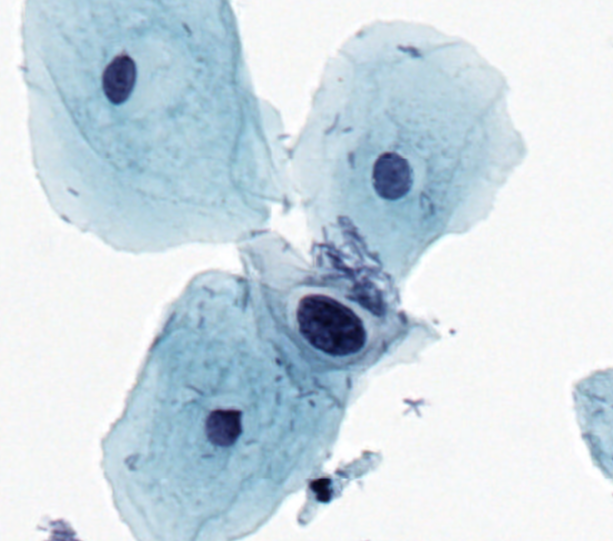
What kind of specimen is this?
Cervical cytology, Papanicolaou stain.
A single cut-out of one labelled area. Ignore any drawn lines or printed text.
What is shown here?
Interpretation: LSIL.